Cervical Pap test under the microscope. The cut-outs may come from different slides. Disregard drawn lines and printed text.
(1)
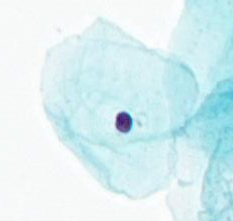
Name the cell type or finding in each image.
Superficial squamous cell(s). Category: normal cellular component.
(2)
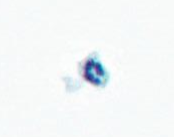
This shows polymorphonuclear neutrophil(s).
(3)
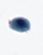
Basal cell(s).